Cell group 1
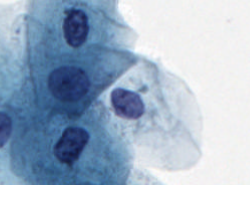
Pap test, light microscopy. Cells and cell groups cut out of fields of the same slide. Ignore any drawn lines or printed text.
This shows intermediate squamous cell(s).
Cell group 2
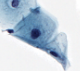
Intermediate squamous cell(s).
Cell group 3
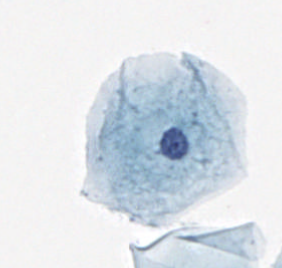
The finding here is intermediate squamous cell(s).
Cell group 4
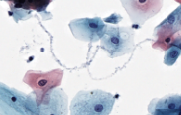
Candida spp.